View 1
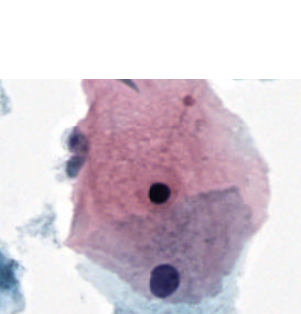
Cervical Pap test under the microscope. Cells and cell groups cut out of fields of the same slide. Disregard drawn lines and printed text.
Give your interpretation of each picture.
Superficial squamous cell(s).
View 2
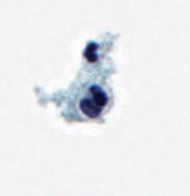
The finding here is neutrophil(s).